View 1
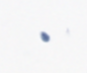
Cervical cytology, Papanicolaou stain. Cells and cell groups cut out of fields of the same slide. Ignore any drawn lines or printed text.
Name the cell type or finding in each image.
This shows Trichomonas vaginalis.
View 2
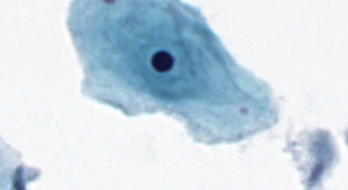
This shows superficial squamous cell(s).
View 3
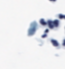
Trichomonas vaginalis. Category: organism.
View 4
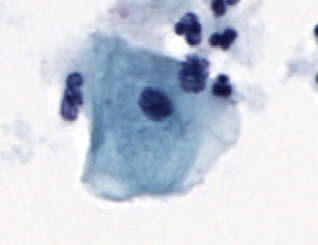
Intermediate squamous cell(s).
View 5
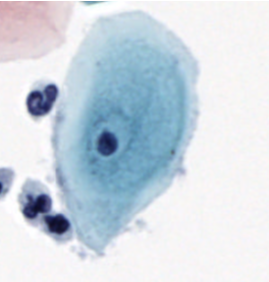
Superficial squamous cell(s).